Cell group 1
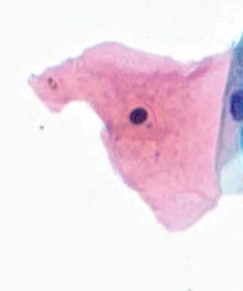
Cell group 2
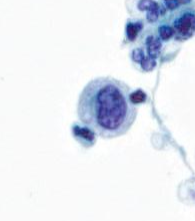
Cervical cytology, Papanicolaou stain.
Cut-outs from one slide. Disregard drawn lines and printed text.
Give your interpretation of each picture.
Cell group 1: superficial squamous cell(s)
Cell group 2: high-grade squamous intraepithelial lesion (HSIL)